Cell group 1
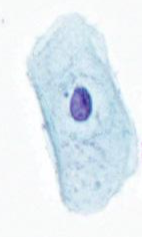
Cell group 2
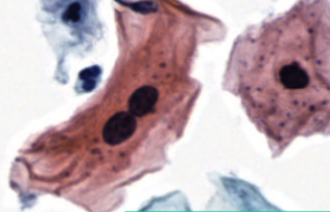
Cervical Pap test under the microscope.
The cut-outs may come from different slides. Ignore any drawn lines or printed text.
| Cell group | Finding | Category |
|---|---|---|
| 1 | intermediate squamous cell(s) | normal cellular component |
| 2 | ASC-US | epithelial cell abnormality, squamous |